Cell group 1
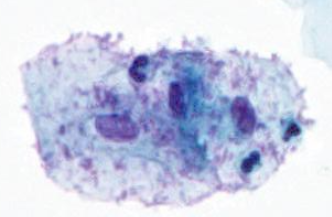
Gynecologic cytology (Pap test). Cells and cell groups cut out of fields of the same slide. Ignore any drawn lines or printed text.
Finding: shift in flora suggestive of bacterial vaginosis
Category: organism
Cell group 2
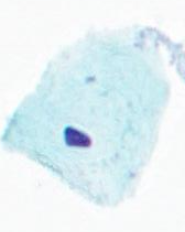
Finding: superficial squamous cell(s)
Category: normal cellular component
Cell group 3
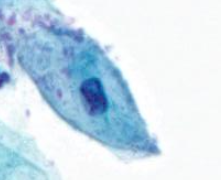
Finding: squamous metaplasia
Category: non-neoplastic finding
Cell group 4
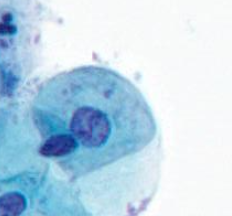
Finding: LSIL
Category: epithelial cell abnormality, squamous